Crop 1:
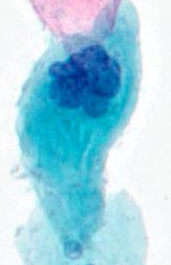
Gynecologic cytology (Pap test).
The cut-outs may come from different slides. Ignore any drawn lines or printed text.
Seen here: HSV-infected cell(s) (category: organism).
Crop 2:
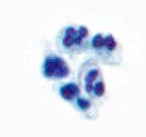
Read as neutrophil(s).
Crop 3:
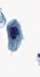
This shows LSIL.